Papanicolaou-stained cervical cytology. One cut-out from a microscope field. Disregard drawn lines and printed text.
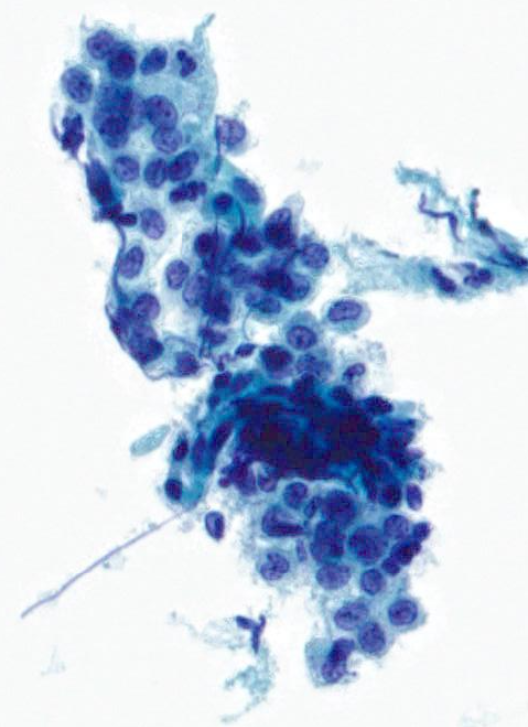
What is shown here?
The finding here is parabasal cell(s).